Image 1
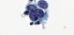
Gynecologic cytology (Pap test).
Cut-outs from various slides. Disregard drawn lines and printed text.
Seen here: ASC-H (category: epithelial cell abnormality, squamous).
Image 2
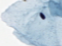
Seen here: superficial squamous cell(s) (category: normal cellular component).
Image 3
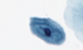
Squamous metaplasia. Category: non-neoplastic finding.
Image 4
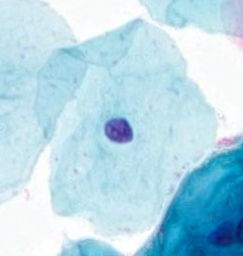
This shows intermediate squamous cell(s).
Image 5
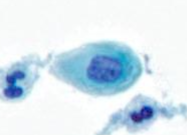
Squamous metaplasia. Category: non-neoplastic finding.